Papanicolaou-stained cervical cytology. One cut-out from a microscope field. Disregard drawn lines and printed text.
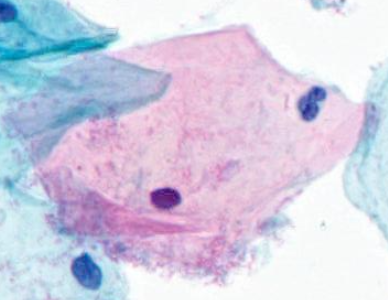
The finding here is superficial squamous cell(s).